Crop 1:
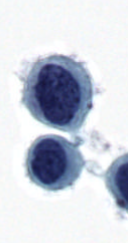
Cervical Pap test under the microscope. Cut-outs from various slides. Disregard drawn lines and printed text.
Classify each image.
This shows HSIL.
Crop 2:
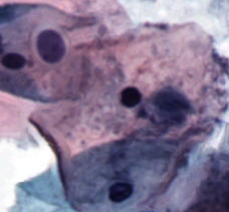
Superficial squamous cell(s). Category: normal cellular component.
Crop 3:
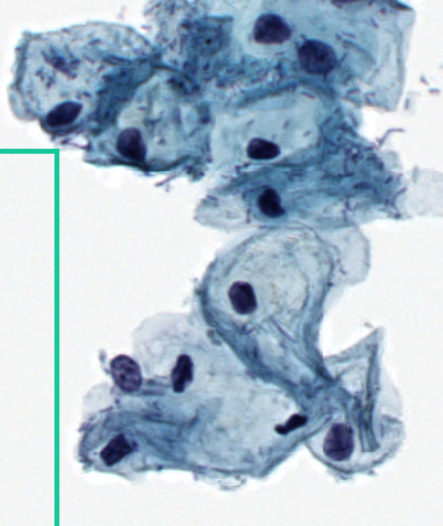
Seen here: intermediate squamous cell(s) (category: normal cellular component).
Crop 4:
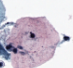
Superficial squamous cell(s). Category: normal cellular component.
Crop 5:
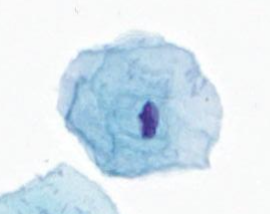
Interpretation: intermediate squamous cell(s).